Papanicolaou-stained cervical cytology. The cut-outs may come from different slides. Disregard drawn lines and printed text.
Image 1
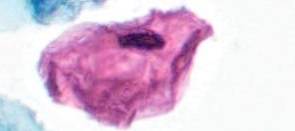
This shows ASC-US.
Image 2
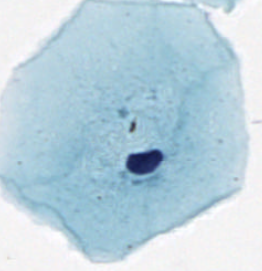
Intermediate squamous cell(s).
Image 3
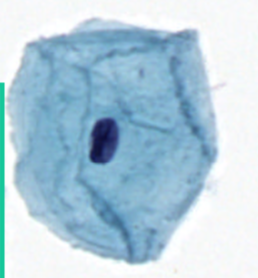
This shows intermediate squamous cell(s).
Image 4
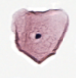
The finding here is superficial squamous cell(s).